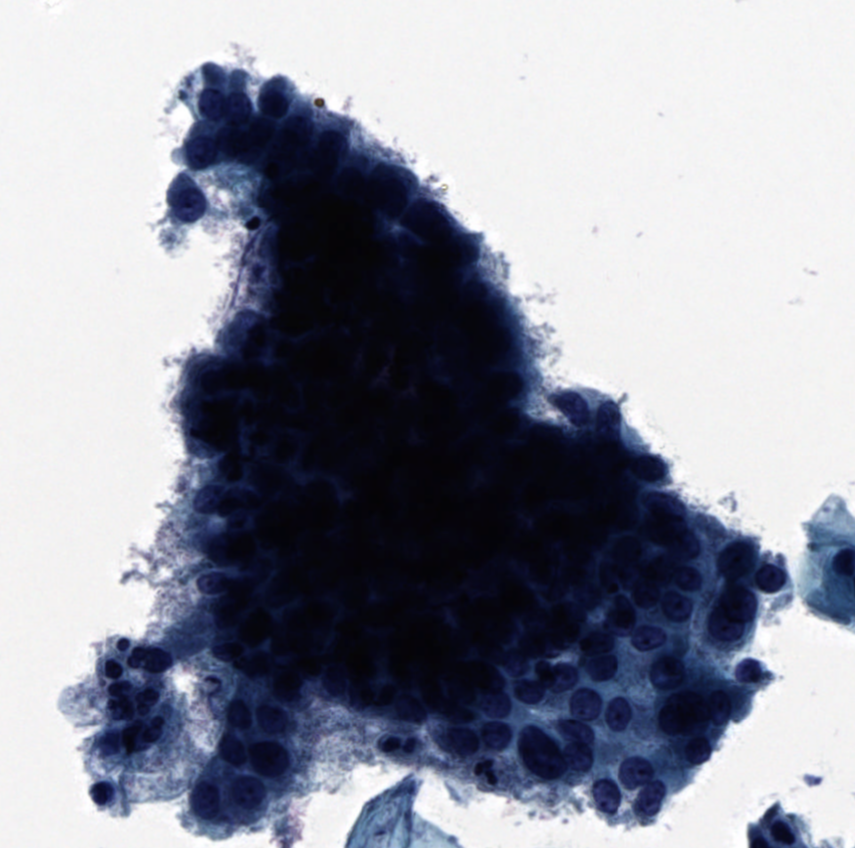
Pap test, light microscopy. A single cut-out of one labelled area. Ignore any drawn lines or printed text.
Finding: endocervical cell(s)
Category: normal cellular component